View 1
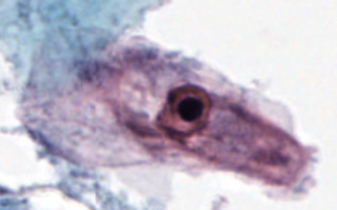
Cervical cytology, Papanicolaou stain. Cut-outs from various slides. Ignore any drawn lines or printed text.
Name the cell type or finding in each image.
Read as superficial squamous cell(s).
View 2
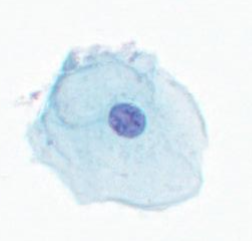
Read as intermediate squamous cell(s).